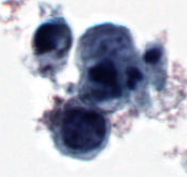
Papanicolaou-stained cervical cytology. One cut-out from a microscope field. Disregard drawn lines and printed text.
Finding: adenocarcinoma, NOS
Category: epithelial cell abnormality, glandular